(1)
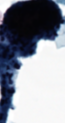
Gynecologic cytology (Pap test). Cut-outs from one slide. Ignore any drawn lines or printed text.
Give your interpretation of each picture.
Interpretation: neutrophil(s).
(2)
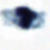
Interpretation: neutrophil(s).